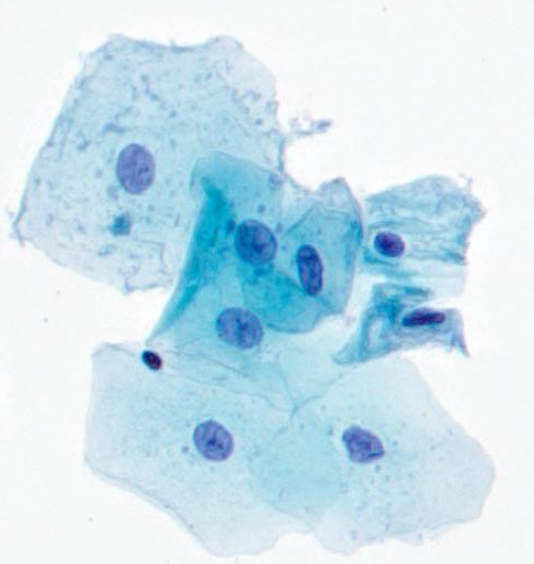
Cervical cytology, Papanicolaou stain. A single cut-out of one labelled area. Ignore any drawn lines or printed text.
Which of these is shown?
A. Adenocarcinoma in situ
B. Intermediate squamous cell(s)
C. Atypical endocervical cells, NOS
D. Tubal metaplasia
B. Intermediate squamous cell(s)